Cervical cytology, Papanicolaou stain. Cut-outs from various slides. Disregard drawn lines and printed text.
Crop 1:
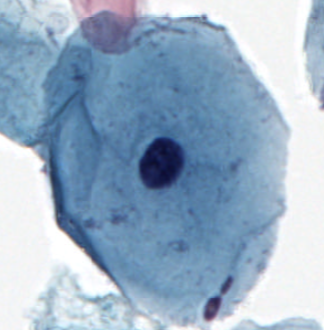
Intermediate squamous cell(s). Category: normal cellular component.
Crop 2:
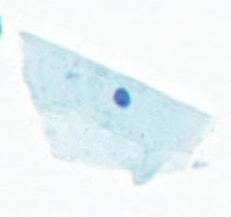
Interpretation: intermediate squamous cell(s).
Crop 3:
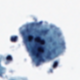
The finding here is Gardnerella vaginalis (shift in flora suggestive of bacterial vaginosis).
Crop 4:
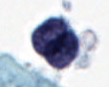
Interpretation: HSIL.
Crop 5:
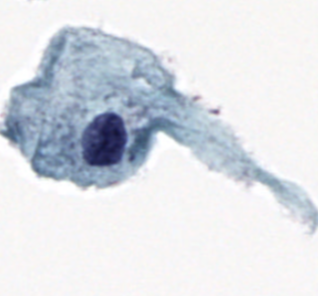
The finding here is ASC-US.